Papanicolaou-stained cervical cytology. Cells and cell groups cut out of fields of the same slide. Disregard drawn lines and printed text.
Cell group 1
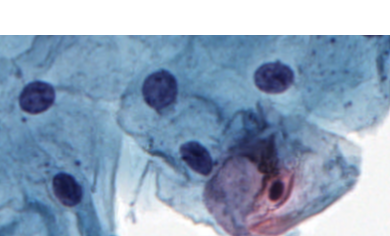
Read as intermediate squamous cell(s).
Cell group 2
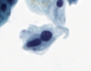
The finding here is atypical squamous cells, cannot exclude HSIL (ASC-H).
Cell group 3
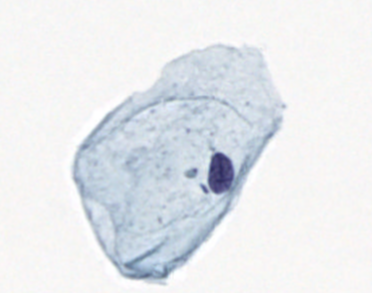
Intermediate squamous cell(s). Category: normal cellular component.
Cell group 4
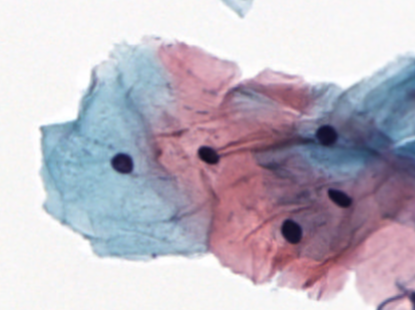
Seen here: superficial squamous cell(s) (category: normal cellular component).